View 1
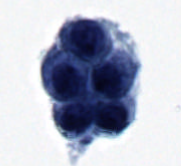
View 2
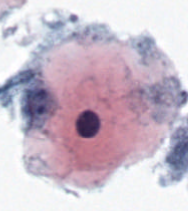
Papanicolaou-stained cervical cytology.
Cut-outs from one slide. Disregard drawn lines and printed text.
View 1: endocervical glandular cell(s)
View 2: superficial squamous cell(s)